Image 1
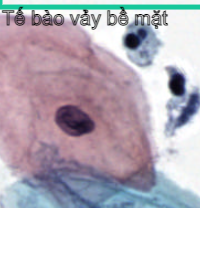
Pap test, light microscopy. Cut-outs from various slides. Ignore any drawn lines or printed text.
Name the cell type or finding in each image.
This shows superficial squamous cell(s).
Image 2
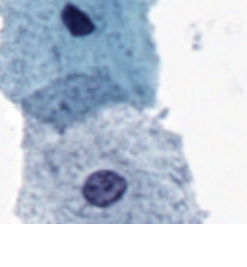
The finding here is intermediate squamous cell(s).
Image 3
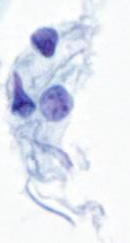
This shows endocervical glandular cell(s).
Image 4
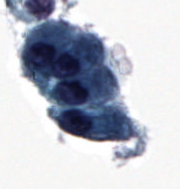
Seen here: endocervical glandular cell(s) (category: normal cellular component).
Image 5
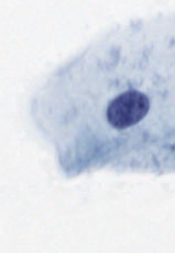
Intermediate squamous cell(s).